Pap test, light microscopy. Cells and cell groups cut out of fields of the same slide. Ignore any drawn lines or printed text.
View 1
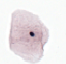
Finding: superficial squamous cell(s)
Category: normal cellular component
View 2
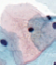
Finding: superficial squamous cell(s)
Category: normal cellular component
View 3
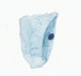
Finding: intermediate squamous cell(s)
Category: normal cellular component
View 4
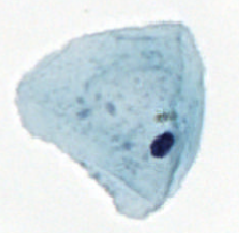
Finding: intermediate squamous cell(s)
Category: normal cellular component
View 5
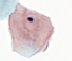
Finding: superficial squamous cell(s)
Category: normal cellular component
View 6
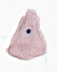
Finding: superficial squamous cell(s)
Category: normal cellular component